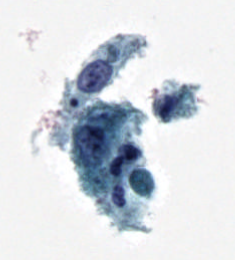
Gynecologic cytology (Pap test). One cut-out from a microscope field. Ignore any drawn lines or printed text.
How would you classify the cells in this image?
Interpretation: LSIL.